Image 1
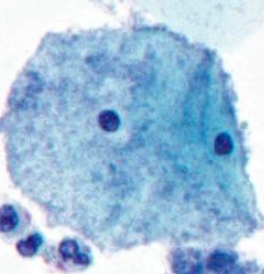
Cervical cytology, Papanicolaou stain.
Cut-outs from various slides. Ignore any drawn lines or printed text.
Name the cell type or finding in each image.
Seen here: shift in flora suggestive of bacterial vaginosis (category: organism).
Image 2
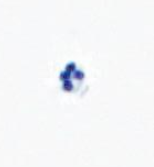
Read as polymorphonuclear neutrophil(s).